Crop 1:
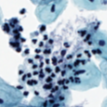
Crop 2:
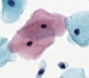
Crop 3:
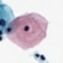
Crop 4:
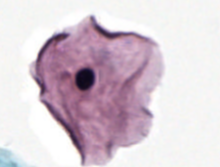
Cervical cytology, Papanicolaou stain.
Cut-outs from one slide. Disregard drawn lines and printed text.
Crop 1: polymorphonuclear neutrophil(s)
Crop 2: superficial squamous cell(s)
Crop 3: superficial squamous cell(s)
Crop 4: superficial squamous cell(s)